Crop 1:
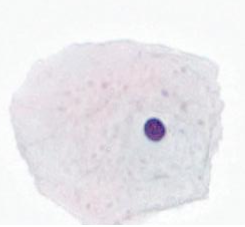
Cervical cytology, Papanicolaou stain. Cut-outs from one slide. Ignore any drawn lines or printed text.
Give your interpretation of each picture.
Read as superficial squamous cell(s).
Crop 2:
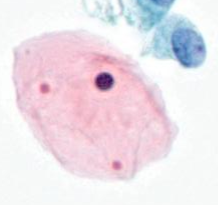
Interpretation: superficial squamous cell(s).
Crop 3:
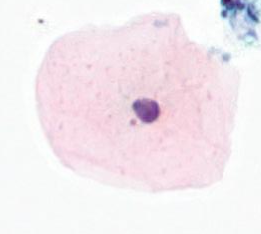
Seen here: superficial squamous cell(s) (category: normal cellular component).
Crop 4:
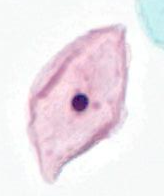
The finding here is superficial squamous cell(s).
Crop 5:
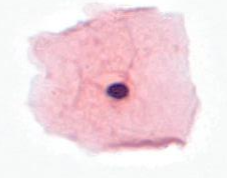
Read as superficial squamous cell(s).
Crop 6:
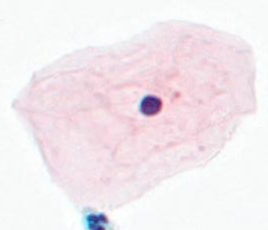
Read as superficial squamous cell(s).
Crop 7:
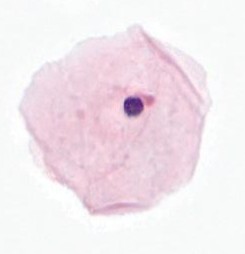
Superficial squamous cell(s).
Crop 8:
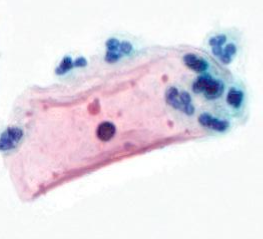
Superficial squamous cell(s). Category: normal cellular component.